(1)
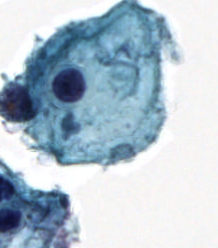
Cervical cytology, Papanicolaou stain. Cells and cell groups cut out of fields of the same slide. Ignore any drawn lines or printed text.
The finding here is intermediate squamous cell(s).
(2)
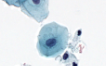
Interpretation: parabasal cell(s).
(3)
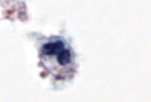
Read as neutrophil(s).
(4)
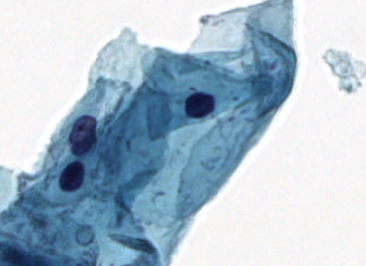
This shows intermediate squamous cell(s).
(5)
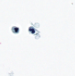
This shows neutrophil(s).
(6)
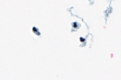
Neutrophil(s).
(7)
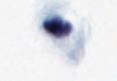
Neutrophil(s).
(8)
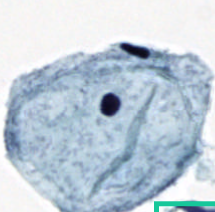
Superficial squamous cell(s).